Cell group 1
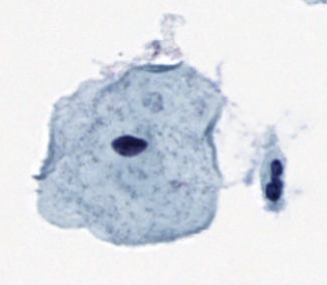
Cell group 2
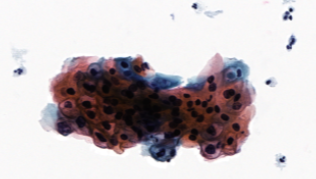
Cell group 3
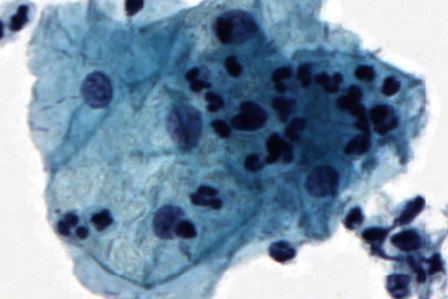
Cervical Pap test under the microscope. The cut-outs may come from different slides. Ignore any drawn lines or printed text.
Cell group 1: intermediate squamous cell(s)
Cell group 2: LSIL
Cell group 3: intermediate squamous cell(s)